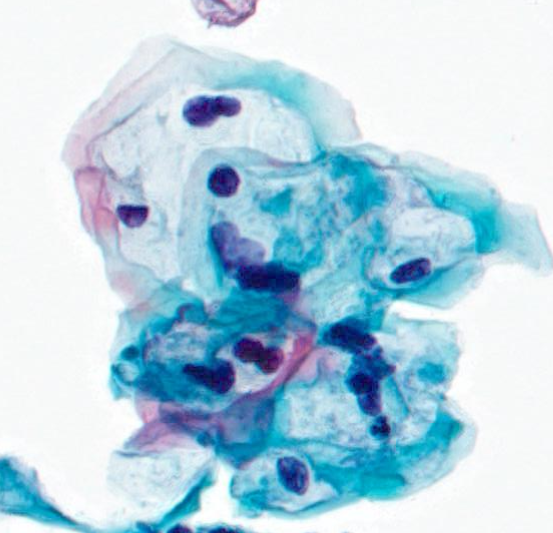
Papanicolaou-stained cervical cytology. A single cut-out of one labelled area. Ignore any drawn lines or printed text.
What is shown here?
This shows low-grade squamous intraepithelial lesion (LSIL).